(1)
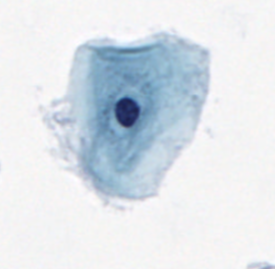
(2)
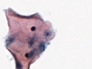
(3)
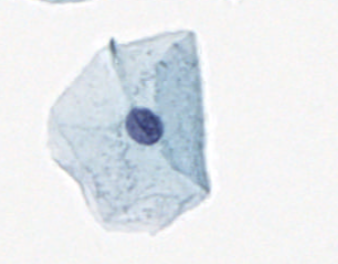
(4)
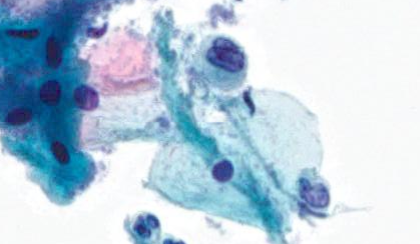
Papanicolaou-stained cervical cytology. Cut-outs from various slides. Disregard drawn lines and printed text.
Image 1: intermediate squamous cell(s)
Image 2: Trichomonas vaginalis
Image 3: intermediate squamous cell(s)
Image 4: LSIL